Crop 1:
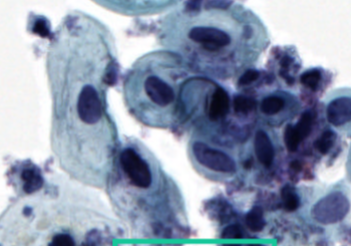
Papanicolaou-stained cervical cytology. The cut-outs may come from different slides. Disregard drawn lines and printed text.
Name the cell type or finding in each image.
Seen here: ASC-H (category: epithelial cell abnormality, squamous).
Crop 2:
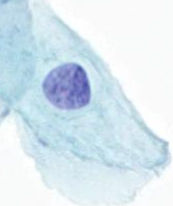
The finding here is intermediate squamous cell(s).
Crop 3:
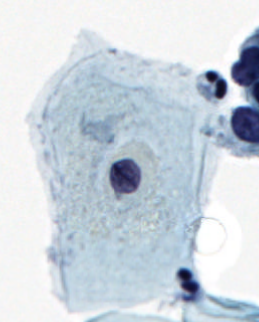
This shows intermediate squamous cell(s).
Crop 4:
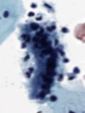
This shows endocervical glandular cell(s).
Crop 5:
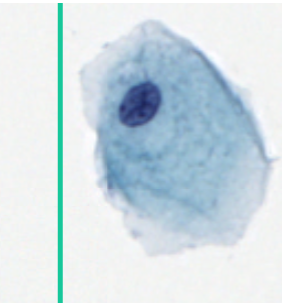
Read as intermediate squamous cell(s).